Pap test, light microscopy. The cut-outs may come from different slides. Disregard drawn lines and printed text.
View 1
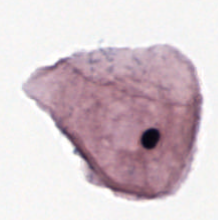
The finding here is superficial squamous cell(s).
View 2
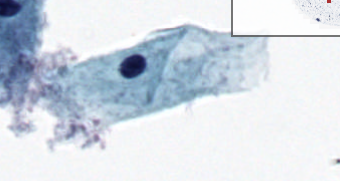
Intermediate squamous cell(s). Category: normal cellular component.